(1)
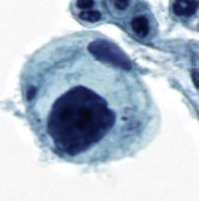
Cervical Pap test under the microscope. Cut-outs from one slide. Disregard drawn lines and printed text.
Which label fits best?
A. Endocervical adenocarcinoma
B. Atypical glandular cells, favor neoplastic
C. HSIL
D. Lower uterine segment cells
C. HSIL
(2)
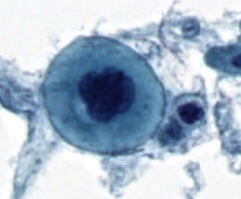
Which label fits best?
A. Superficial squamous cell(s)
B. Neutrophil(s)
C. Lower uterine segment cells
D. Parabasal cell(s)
D. Parabasal cell(s)
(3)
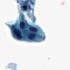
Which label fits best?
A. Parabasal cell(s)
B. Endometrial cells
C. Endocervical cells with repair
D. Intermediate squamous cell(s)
A. Parabasal cell(s)